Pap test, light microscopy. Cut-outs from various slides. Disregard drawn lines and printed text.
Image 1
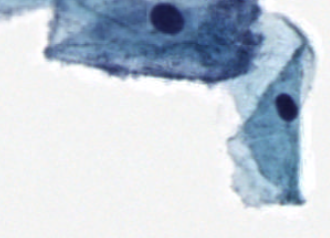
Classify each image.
The finding here is intermediate squamous cell(s).
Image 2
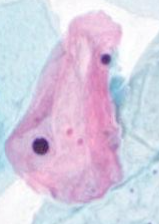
Seen here: superficial squamous cell(s) (category: normal cellular component).
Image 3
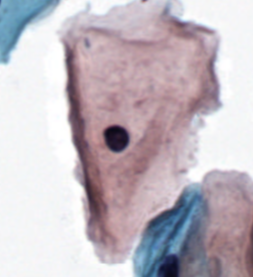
Superficial squamous cell(s). Category: normal cellular component.
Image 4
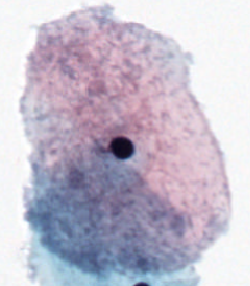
Read as Gardnerella vaginalis (shift in flora suggestive of bacterial vaginosis).
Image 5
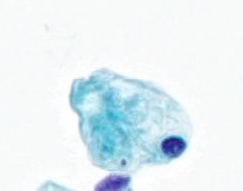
The finding here is superficial squamous cell(s).
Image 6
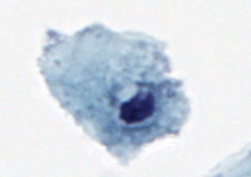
Superficial squamous cell(s). Category: normal cellular component.